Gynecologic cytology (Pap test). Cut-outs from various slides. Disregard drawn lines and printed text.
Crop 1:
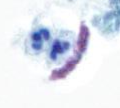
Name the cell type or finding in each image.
This shows polymorphonuclear neutrophil(s).
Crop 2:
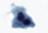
ASC-H.
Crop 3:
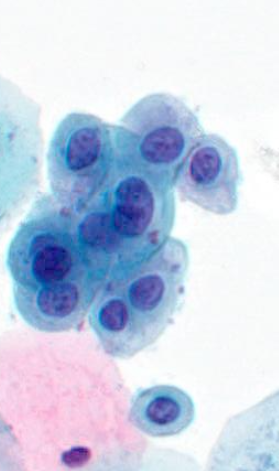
ASC-H.
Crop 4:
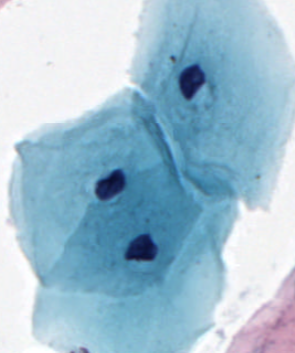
Seen here: intermediate squamous cell(s) (category: normal cellular component).
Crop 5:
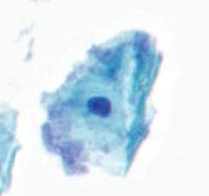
Gardnerella vaginalis.
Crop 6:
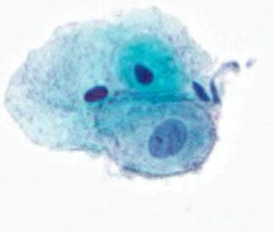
ASC-US.
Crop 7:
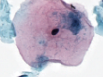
Interpretation: superficial squamous cell(s).
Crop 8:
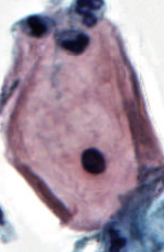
Superficial squamous cell(s). Category: normal cellular component.